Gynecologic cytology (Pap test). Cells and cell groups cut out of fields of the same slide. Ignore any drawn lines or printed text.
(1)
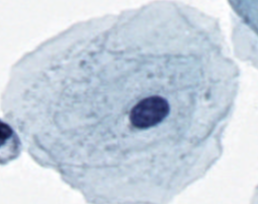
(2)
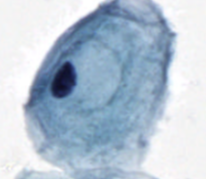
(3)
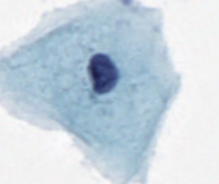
Image 1: intermediate squamous cell(s)
Image 2: superficial squamous cell(s)
Image 3: intermediate squamous cell(s)